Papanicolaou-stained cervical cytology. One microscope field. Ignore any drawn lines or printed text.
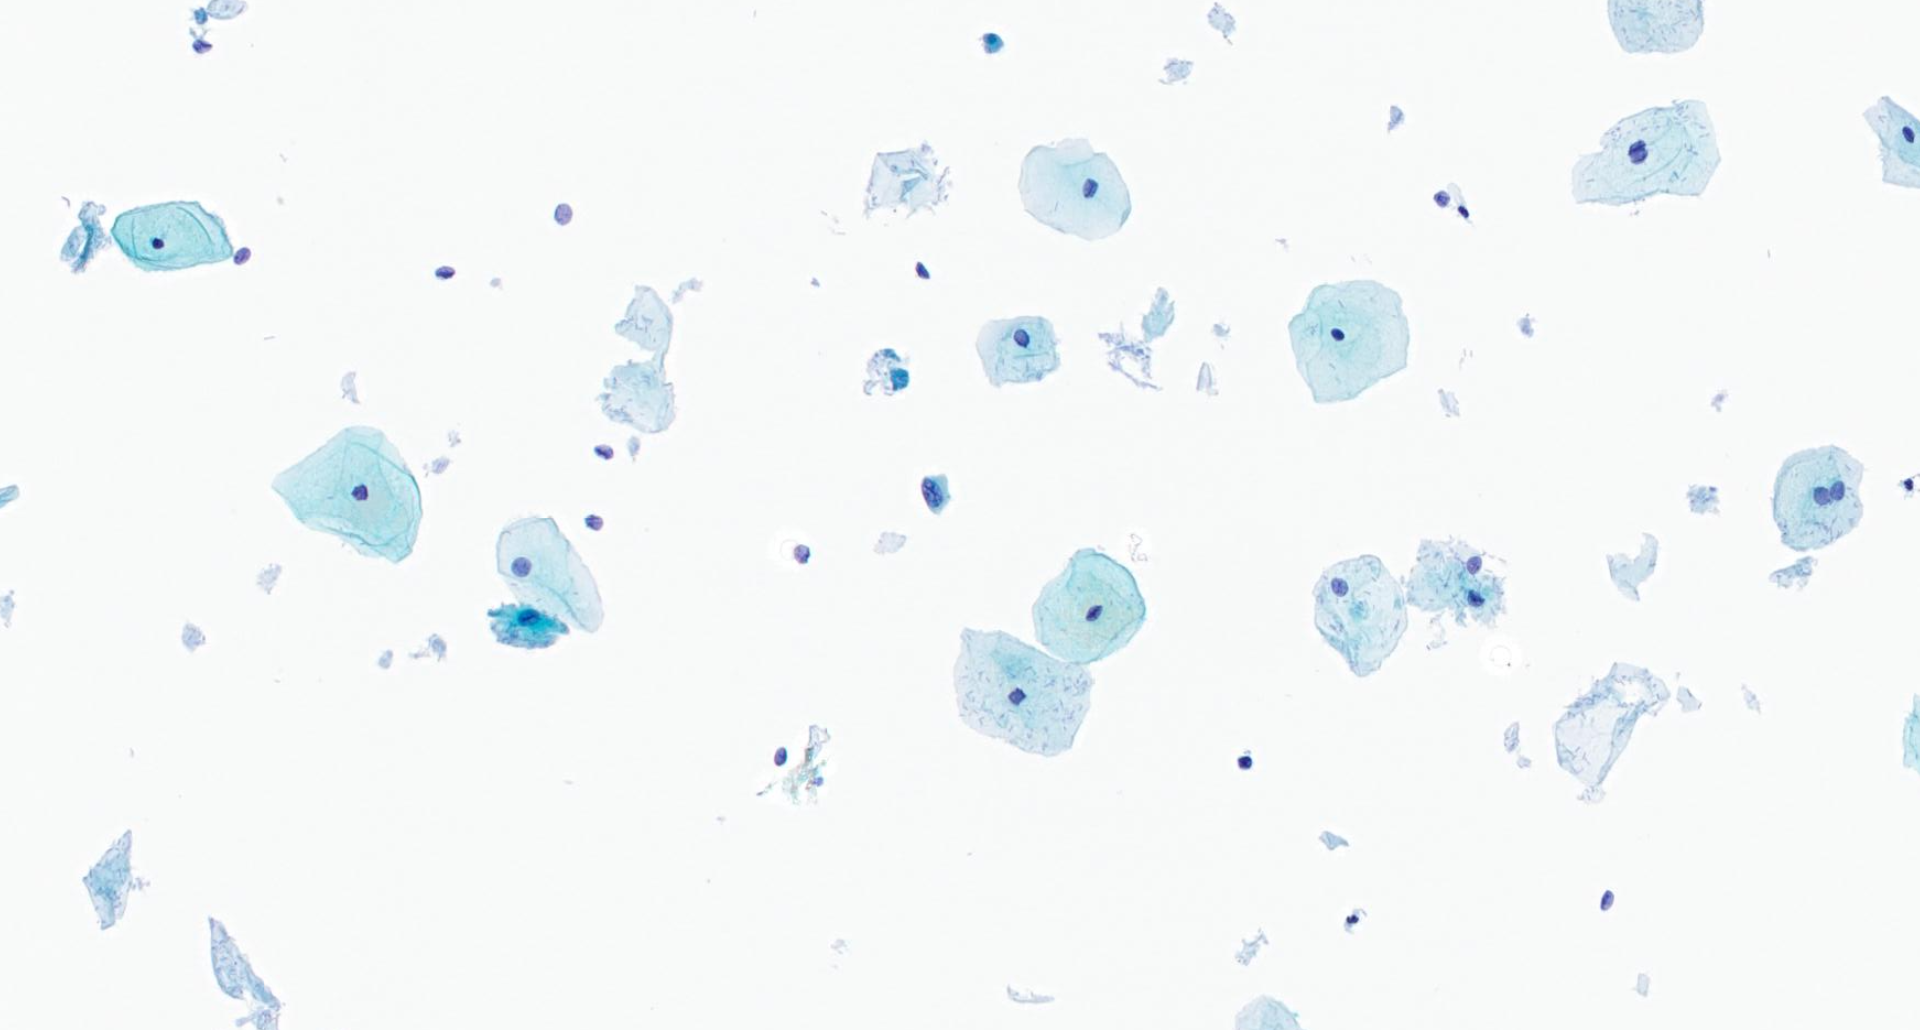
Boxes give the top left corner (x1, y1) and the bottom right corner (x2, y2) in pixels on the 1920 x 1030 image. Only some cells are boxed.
- x1=81, y1=194, x2=253, y2=301: superficial squamous cell(s)
- x1=219, y1=238, x2=258, y2=279: lymphocyte(s)
- x1=244, y1=410, x2=461, y2=584: intermediate squamous cell(s)
- x1=419, y1=249, x2=468, y2=288: lymphocyte(s)
- x1=471, y1=498, x2=614, y2=684: intermediate squamous cell(s)
- x1=539, y1=196, x2=589, y2=241: lymphocyte(s)
- x1=579, y1=438, x2=631, y2=476: lymphocyte(s)
- x1=755, y1=718, x2=800, y2=778: lymphocyte(s)
- x1=776, y1=532, x2=828, y2=572: lymphocyte(s)
- x1=899, y1=459, x2=988, y2=527: parabasal cell(s)
- x1=948, y1=536, x2=1167, y2=770: intermediate squamous cell(s)
- x1=954, y1=305, x2=1100, y2=410: intermediate squamous cell(s)
- x1=1000, y1=120, x2=1165, y2=264: intermediate squamous cell(s)
- x1=1258, y1=264, x2=1439, y2=421: superficial squamous cell(s)
- x1=1297, y1=545, x2=1413, y2=692: intermediate squamous cell(s)
- x1=1382, y1=524, x2=1530, y2=643: intermediate squamous cell(s)
- x1=1551, y1=82, x2=1751, y2=220: intermediate squamous cell(s)
- x1=1744, y1=426, x2=1879, y2=587: intermediate squamous cell(s)